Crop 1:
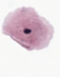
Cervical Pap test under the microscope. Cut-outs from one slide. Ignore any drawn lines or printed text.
Finding: superficial squamous cell(s)
Category: normal cellular component
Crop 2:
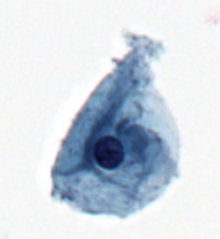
Finding: intermediate squamous cell(s)
Category: normal cellular component